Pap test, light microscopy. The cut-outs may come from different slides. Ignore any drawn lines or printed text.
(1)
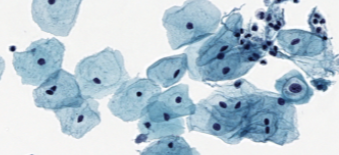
Low-grade squamous intraepithelial lesion (LSIL).
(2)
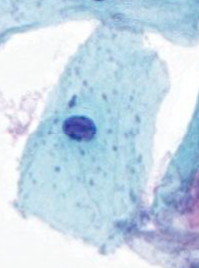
This shows intermediate squamous cell(s).
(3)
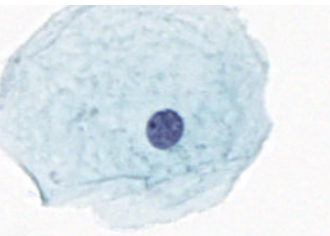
Interpretation: intermediate squamous cell(s).
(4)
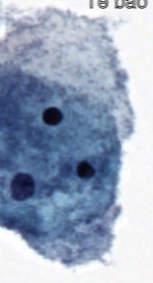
Interpretation: shift in flora suggestive of bacterial vaginosis.
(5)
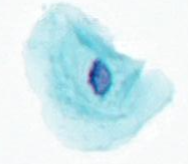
Intermediate squamous cell(s). Category: normal cellular component.